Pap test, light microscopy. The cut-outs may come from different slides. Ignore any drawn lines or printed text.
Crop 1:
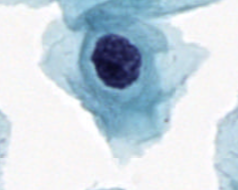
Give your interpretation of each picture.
LSIL.
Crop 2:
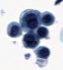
High-grade squamous intraepithelial lesion (HSIL).
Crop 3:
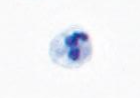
Interpretation: neutrophil(s).
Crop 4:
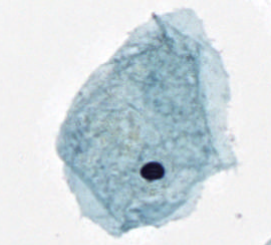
Seen here: superficial squamous cell(s) (category: normal cellular component).